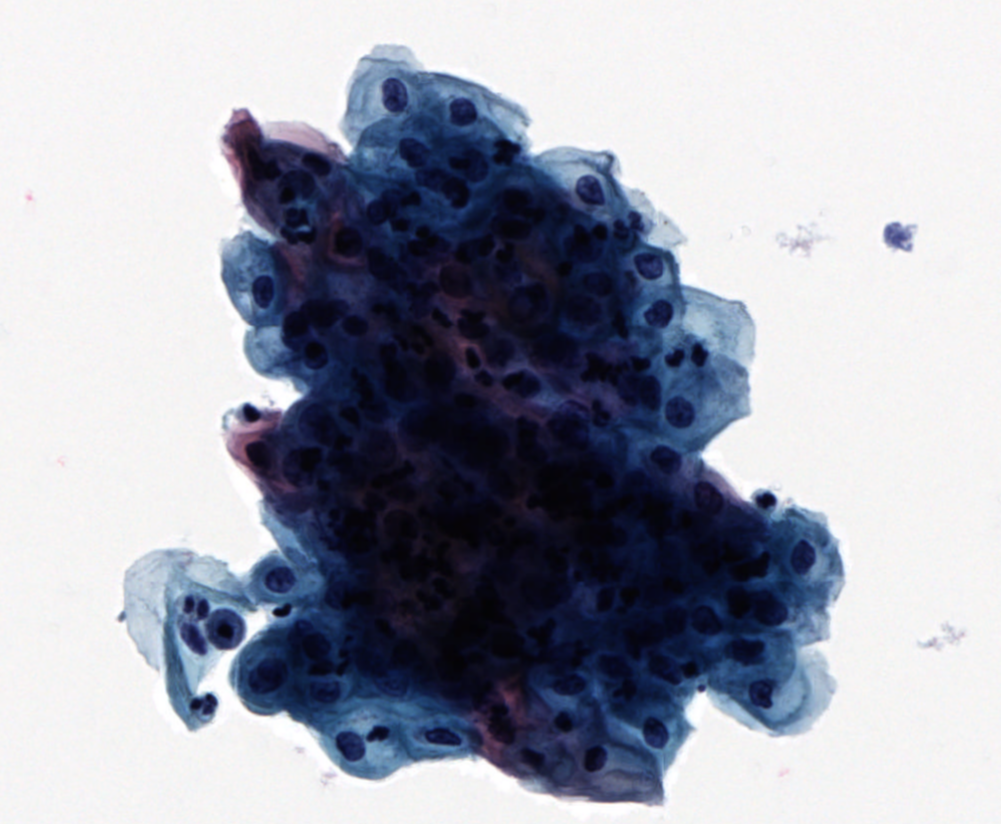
Cervical cytology, Papanicolaou stain.
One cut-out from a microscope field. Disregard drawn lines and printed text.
Read as intermediate squamous cell(s).